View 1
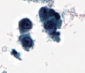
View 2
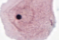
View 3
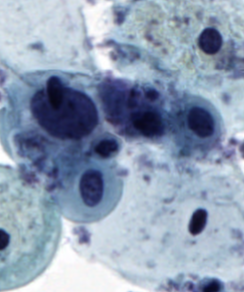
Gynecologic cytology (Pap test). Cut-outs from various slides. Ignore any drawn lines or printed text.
View 1: atypical squamous cells, cannot exclude HSIL (ASC-H)
View 2: superficial squamous cell(s)
View 3: HSIL